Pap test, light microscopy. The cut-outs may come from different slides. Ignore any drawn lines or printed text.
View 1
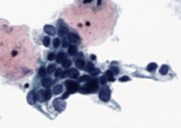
The finding here is endometrial cells.
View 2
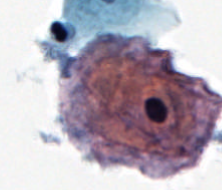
Interpretation: superficial squamous cell(s).
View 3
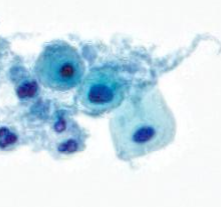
This shows parabasal cell(s).
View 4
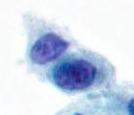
ASC-US. Category: epithelial cell abnormality, squamous.
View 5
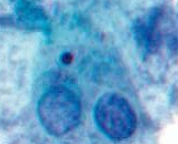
LSIL.